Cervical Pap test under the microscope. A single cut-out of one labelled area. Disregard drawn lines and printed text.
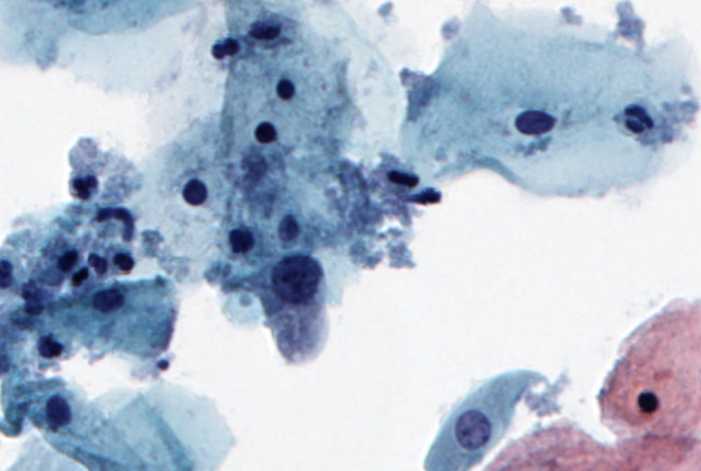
{"finding": "endocervical cell(s)", "category": "normal cellular component"}